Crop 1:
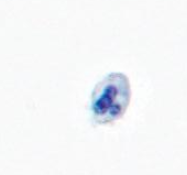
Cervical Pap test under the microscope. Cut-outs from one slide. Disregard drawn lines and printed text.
Finding: neutrophil(s)
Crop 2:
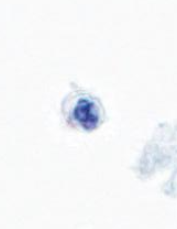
Finding: neutrophil(s)
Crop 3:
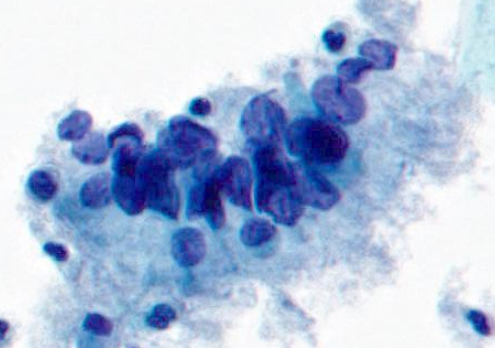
Finding: endocervical cell(s)
Category: normal cellular component
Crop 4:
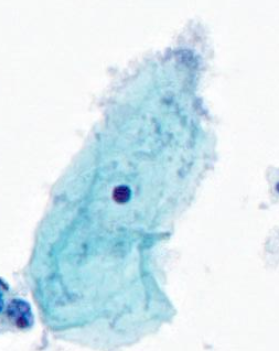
Finding: superficial squamous cell(s)
Category: normal cellular component
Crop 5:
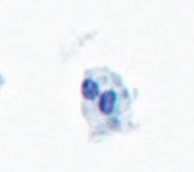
Finding: neutrophil(s)